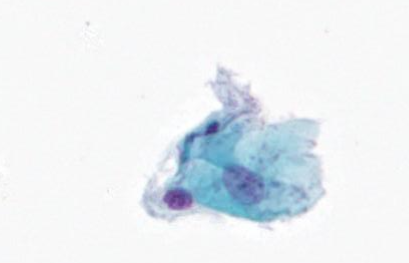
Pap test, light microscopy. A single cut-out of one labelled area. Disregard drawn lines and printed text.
Finding: squamous cell(s) with repair
Category: non-neoplastic finding